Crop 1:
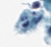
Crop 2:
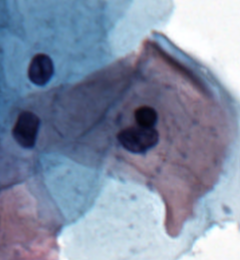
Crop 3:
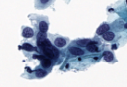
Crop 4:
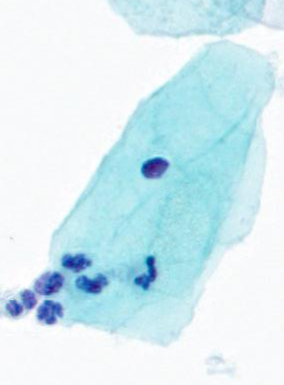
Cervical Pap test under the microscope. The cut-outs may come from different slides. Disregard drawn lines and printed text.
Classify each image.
Crop 1: shift in flora suggestive of bacterial vaginosis
Crop 2: superficial squamous cell(s)
Crop 3: high-grade squamous intraepithelial lesion (HSIL)
Crop 4: superficial squamous cell(s)